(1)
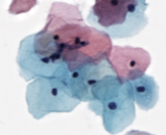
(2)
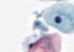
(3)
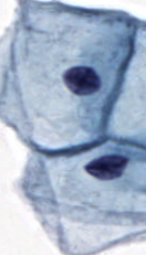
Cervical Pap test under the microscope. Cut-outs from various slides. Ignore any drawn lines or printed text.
Image 1: intermediate squamous cell(s)
Image 2: Trichomonas vaginalis
Image 3: intermediate squamous cell(s)